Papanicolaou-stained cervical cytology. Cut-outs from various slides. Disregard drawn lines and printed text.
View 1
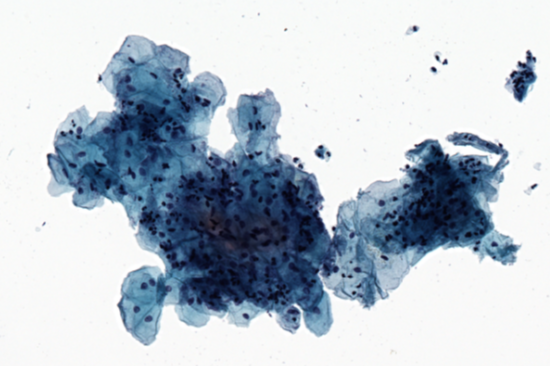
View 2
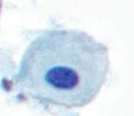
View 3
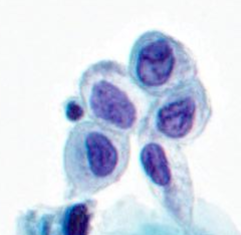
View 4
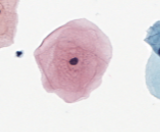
{"view_1": "superficial squamous cell(s)", "view_2": "intermediate squamous cell(s)", "view_3": "ASC-H", "view_4": "superficial squamous cell(s)"}